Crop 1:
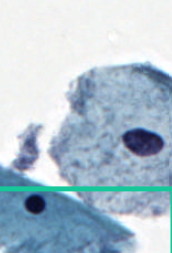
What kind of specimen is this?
Gynecologic cytology (Pap test).
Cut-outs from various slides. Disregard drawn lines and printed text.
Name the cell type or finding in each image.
Read as intermediate squamous cell(s).
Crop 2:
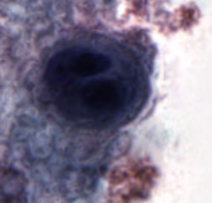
Read as squamous cell carcinoma (SCC).
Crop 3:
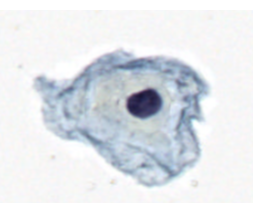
Squamous cell(s) with a perinuclear halo.
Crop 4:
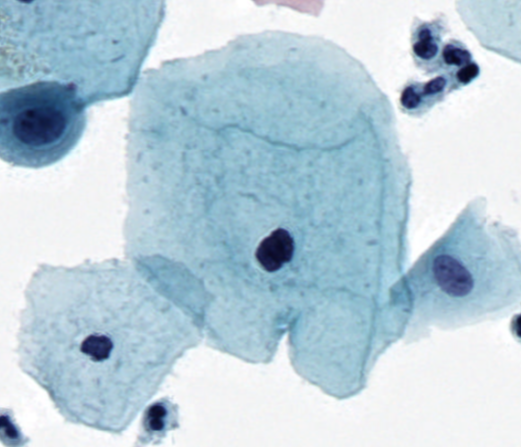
Read as intermediate squamous cell(s).